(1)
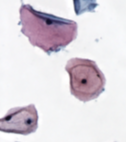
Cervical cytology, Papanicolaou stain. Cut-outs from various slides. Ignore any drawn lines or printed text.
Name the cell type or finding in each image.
Superficial squamous cell(s).
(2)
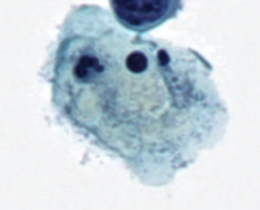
This shows superficial squamous cell(s).